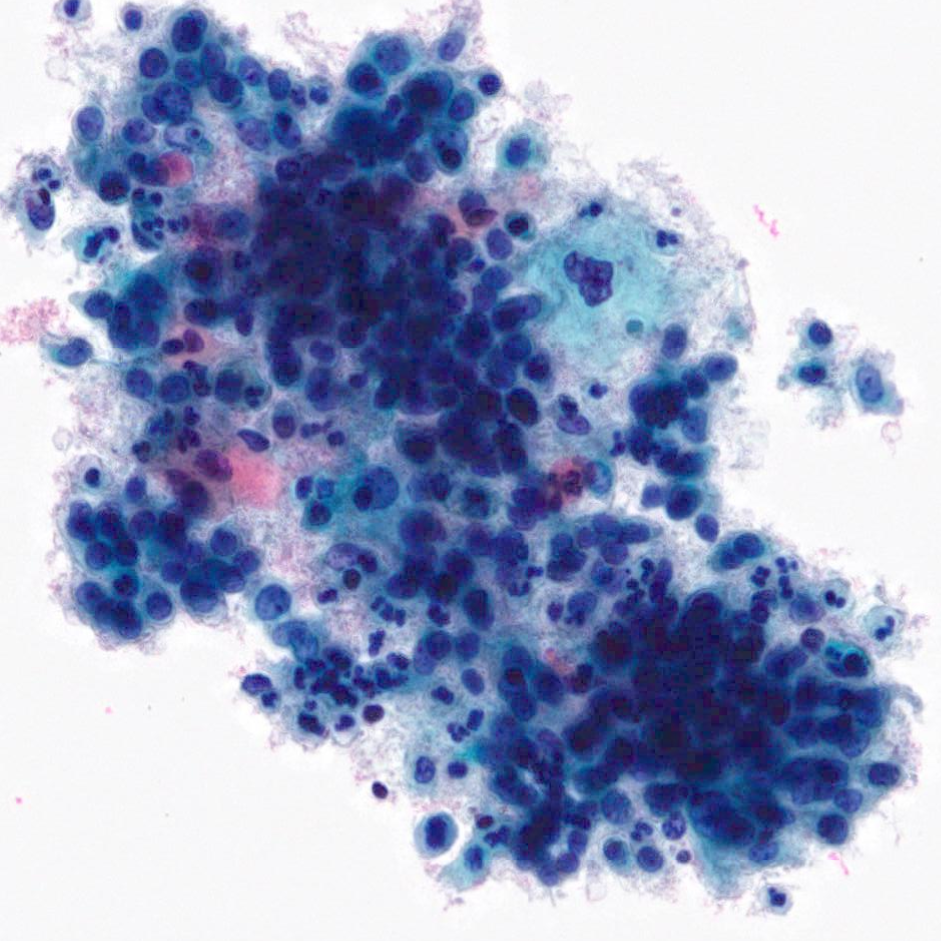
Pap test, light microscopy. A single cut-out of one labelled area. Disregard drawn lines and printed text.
Finding: squamous cell carcinoma
Category: epithelial cell abnormality, squamous